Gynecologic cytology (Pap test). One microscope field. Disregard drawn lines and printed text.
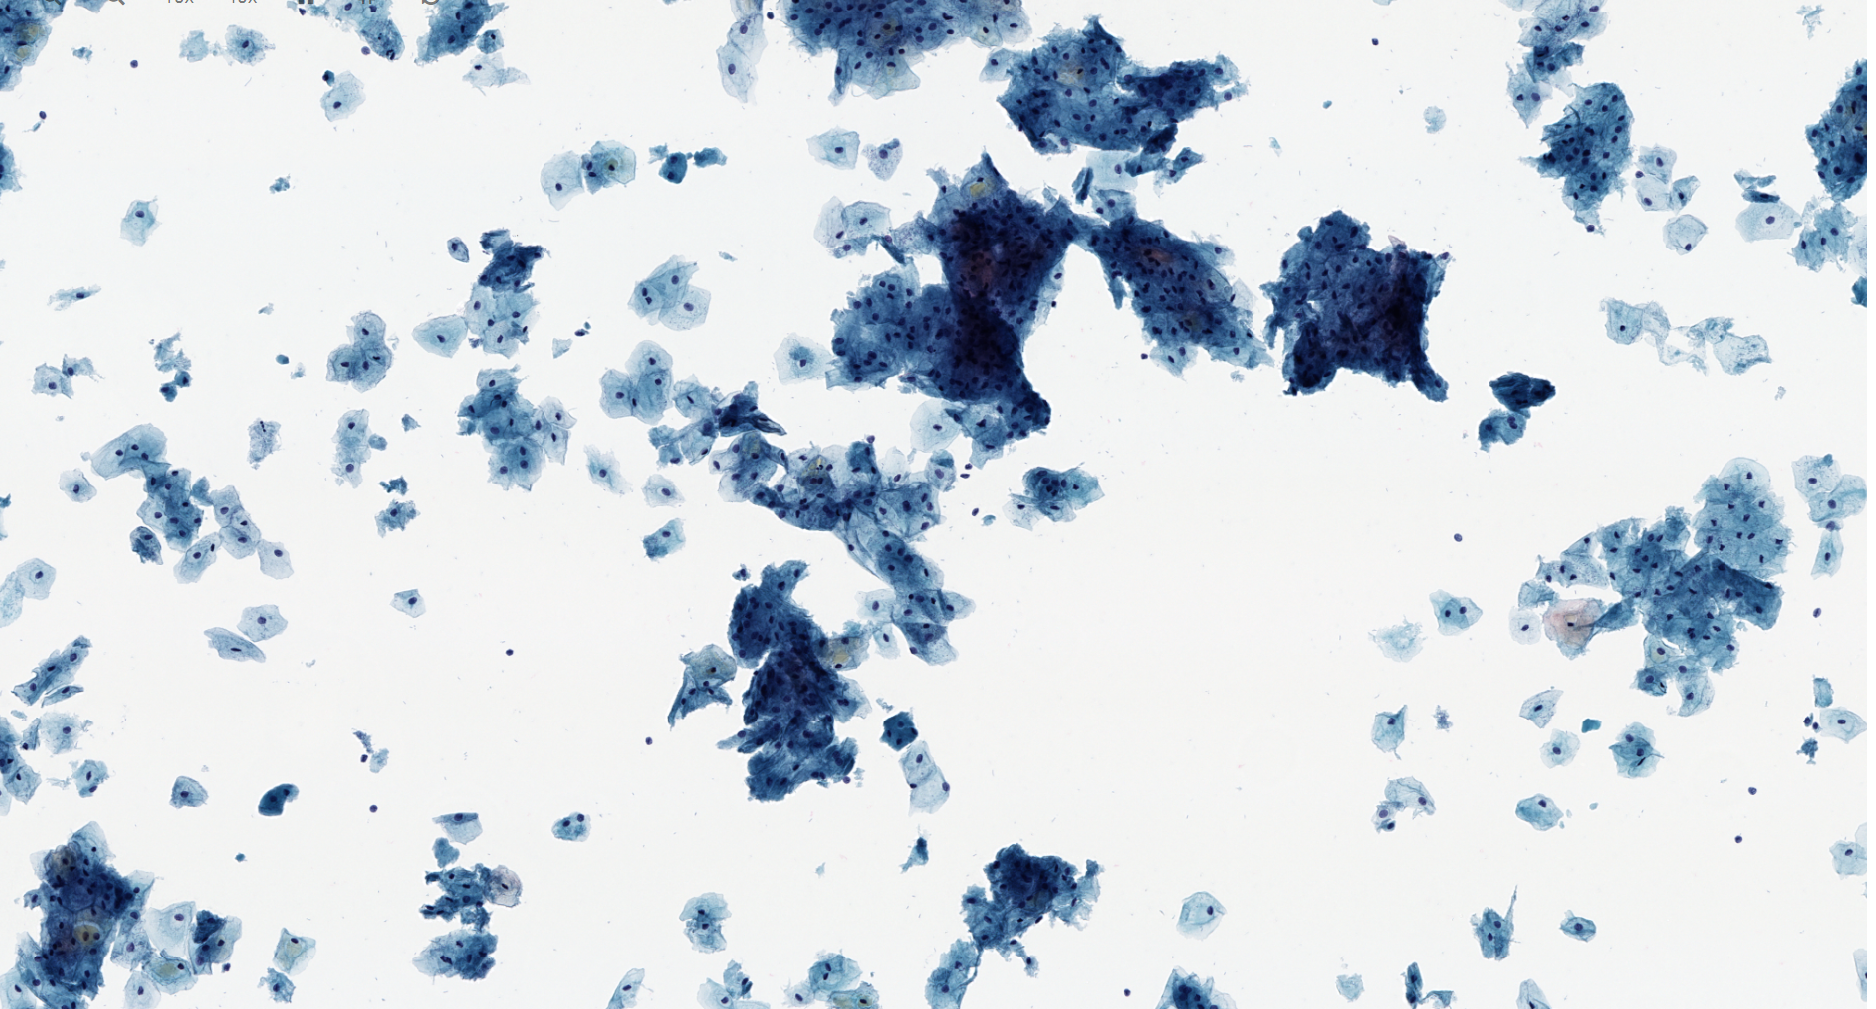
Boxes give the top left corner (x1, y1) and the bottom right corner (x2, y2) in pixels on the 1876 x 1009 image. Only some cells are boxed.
Intermediate squamous cell(s) at x1=601, y1=223, x2=745, y2=354
Superficial squamous cell(s) at x1=1494, y1=661, x2=1611, y2=855